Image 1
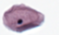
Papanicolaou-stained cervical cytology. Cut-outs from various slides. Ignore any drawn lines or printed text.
Finding: superficial squamous cell(s)
Category: normal cellular component
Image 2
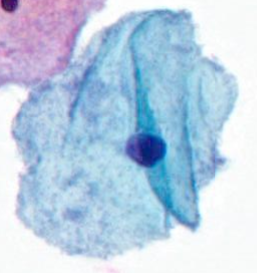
Finding: Gardnerella vaginalis
Category: organism
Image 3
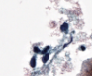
Finding: atypical glandular cells, not otherwise specified (AGC-NOS)
Category: epithelial cell abnormality, glandular